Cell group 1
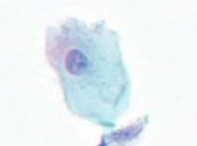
Gynecologic cytology (Pap test).
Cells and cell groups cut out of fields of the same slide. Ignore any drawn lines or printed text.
Intermediate squamous cell(s). Category: normal cellular component.
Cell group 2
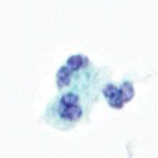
Interpretation: neutrophil(s).
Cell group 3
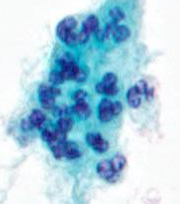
Interpretation: neutrophil(s).
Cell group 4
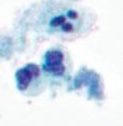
Read as neutrophil(s).
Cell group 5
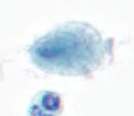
Trichomonas vaginalis.
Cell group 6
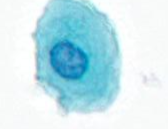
The finding here is intermediate squamous cell(s).